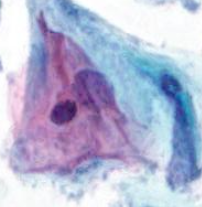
Gynecologic cytology (Pap test).
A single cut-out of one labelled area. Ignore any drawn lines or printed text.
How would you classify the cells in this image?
Read as atypical squamous cells of undetermined significance (ASC-US).